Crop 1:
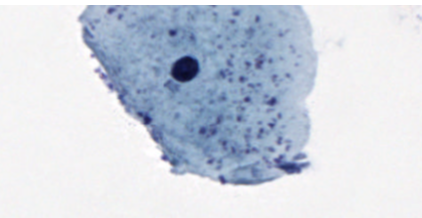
Gynecologic cytology (Pap test).
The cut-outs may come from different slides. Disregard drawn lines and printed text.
Read as superficial squamous cell(s).
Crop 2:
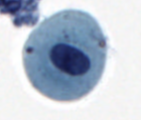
Seen here: parabasal cell(s) (category: normal cellular component).
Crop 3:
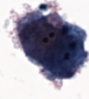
Interpretation: Gardnerella vaginalis.
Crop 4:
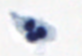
Neutrophil(s).
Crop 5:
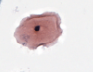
Interpretation: superficial squamous cell(s).
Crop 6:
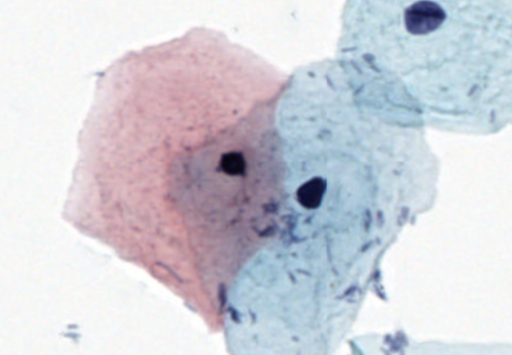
Superficial squamous cell(s). Category: normal cellular component.